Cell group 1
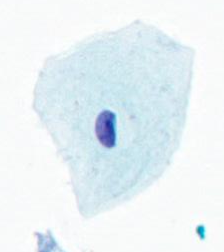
Papanicolaou-stained cervical cytology.
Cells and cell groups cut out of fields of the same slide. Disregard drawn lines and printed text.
This shows intermediate squamous cell(s).
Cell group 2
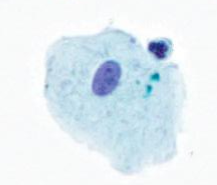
Read as intermediate squamous cell(s).
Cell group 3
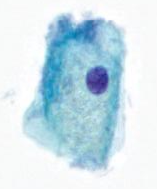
The finding here is intermediate squamous cell(s).
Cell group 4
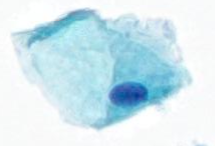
Intermediate squamous cell(s).
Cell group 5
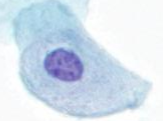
This shows intermediate squamous cell(s).